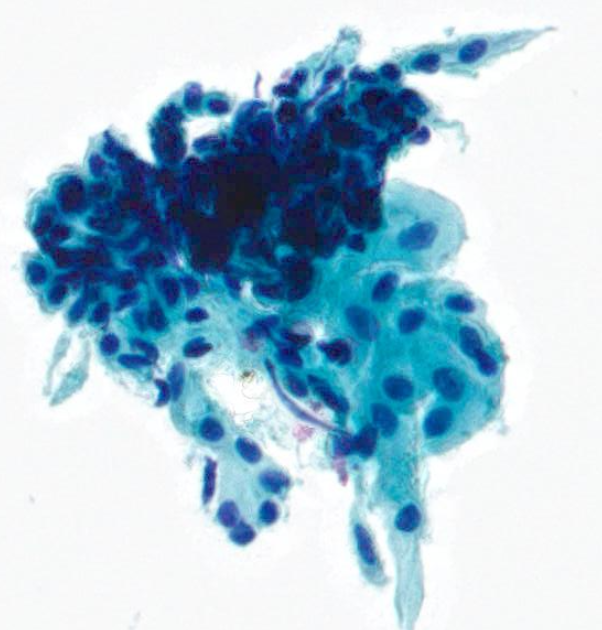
Cervical cytology, Papanicolaou stain.
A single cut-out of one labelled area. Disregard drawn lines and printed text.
{"finding": "squamous metaplasia", "category": "non-neoplastic finding"}